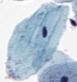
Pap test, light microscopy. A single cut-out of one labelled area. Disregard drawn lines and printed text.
This shows intermediate squamous cell(s).